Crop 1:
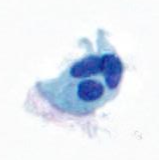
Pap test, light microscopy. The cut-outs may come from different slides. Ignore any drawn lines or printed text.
Interpretation: tubal metaplasia.
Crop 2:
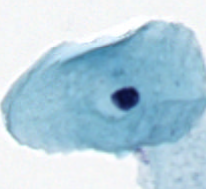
Interpretation: superficial squamous cell(s).
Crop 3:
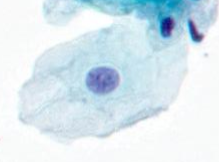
Seen here: intermediate squamous cell(s) (category: normal cellular component).
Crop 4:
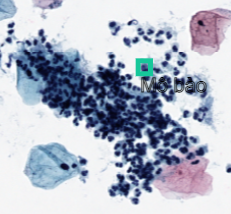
This shows polymorphonuclear neutrophil(s).
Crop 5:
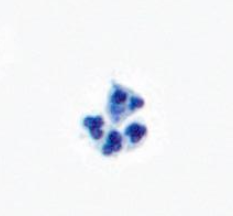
This shows polymorphonuclear neutrophil(s).
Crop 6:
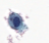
Read as squamous metaplasia.